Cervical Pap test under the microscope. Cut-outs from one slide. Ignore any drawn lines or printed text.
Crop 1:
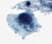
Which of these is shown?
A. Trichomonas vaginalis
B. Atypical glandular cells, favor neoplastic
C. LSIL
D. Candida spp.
C. LSIL
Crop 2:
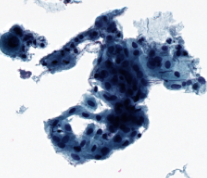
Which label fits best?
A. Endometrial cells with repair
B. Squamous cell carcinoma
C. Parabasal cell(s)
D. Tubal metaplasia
C. Parabasal cell(s)
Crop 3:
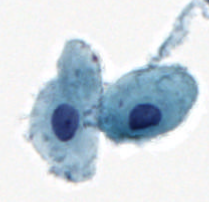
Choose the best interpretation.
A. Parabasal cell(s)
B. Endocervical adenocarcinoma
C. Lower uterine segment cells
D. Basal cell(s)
A. Parabasal cell(s)